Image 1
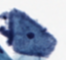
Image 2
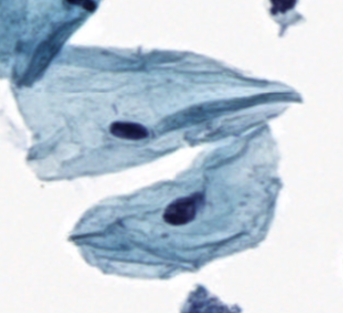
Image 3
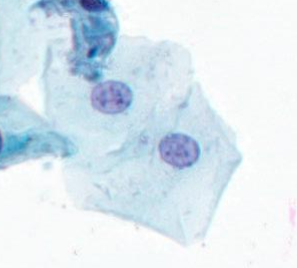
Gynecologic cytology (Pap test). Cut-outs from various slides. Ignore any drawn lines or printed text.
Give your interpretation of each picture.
Image 1: shift in flora suggestive of bacterial vaginosis
Image 2: intermediate squamous cell(s)
Image 3: intermediate squamous cell(s)